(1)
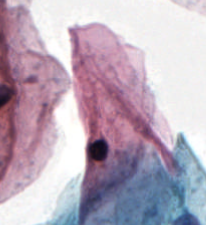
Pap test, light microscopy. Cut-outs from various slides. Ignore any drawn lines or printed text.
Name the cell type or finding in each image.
Interpretation: superficial squamous cell(s).
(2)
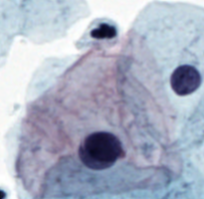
This shows superficial squamous cell(s).
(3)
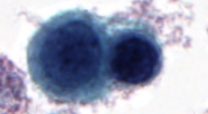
Seen here: adenocarcinoma, not otherwise specified (category: epithelial cell abnormality, glandular).
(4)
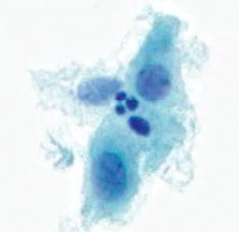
The finding here is squamous metaplasia.
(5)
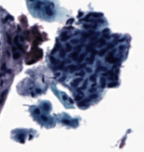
Squamous metaplasia.
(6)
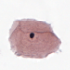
Superficial squamous cell(s). Category: normal cellular component.
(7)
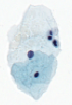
The finding here is intermediate squamous cell(s).
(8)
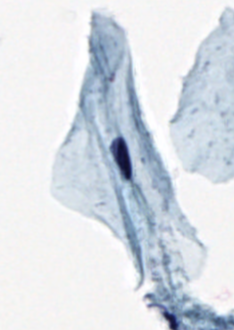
Superficial squamous cell(s).